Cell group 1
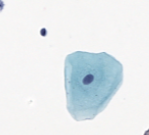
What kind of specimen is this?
Papanicolaou-stained cervical cytology.
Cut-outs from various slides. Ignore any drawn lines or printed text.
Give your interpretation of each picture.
The finding here is intermediate squamous cell(s).
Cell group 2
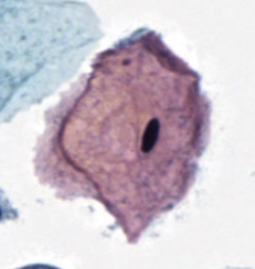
Seen here: superficial squamous cell(s) (category: normal cellular component).
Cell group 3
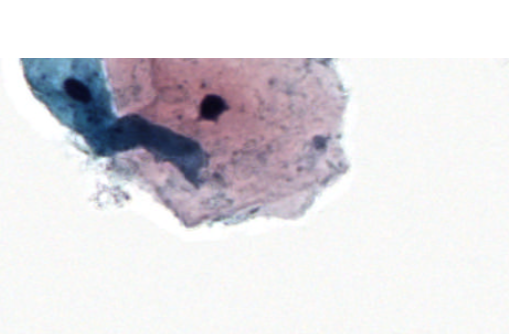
Superficial squamous cell(s). Category: normal cellular component.
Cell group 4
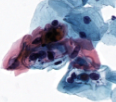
LSIL.
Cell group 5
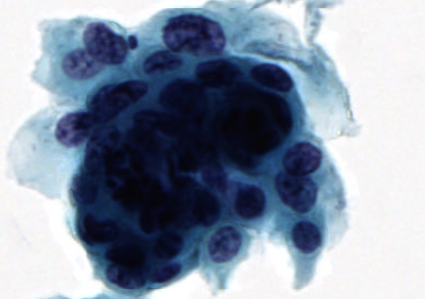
Interpretation: HSIL.
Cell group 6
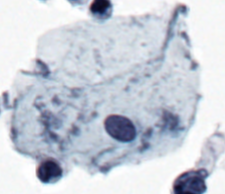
Seen here: intermediate squamous cell(s) (category: normal cellular component).